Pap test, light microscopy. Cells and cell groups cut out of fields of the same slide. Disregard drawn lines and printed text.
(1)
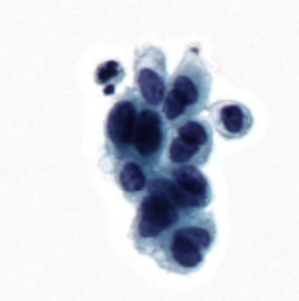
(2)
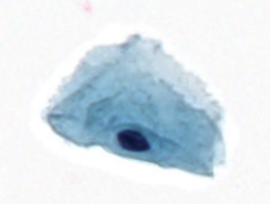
Image 1: HSIL
Image 2: intermediate squamous cell(s)